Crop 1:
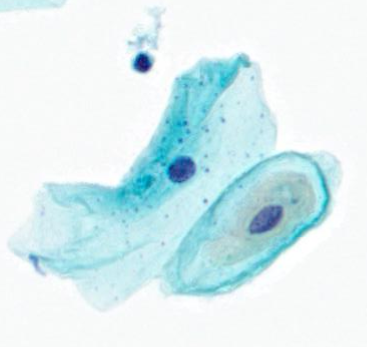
Cervical cytology, Papanicolaou stain.
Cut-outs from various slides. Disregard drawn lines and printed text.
This shows intermediate squamous cell(s).
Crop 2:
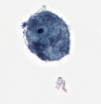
Interpretation: shift in flora suggestive of bacterial vaginosis.
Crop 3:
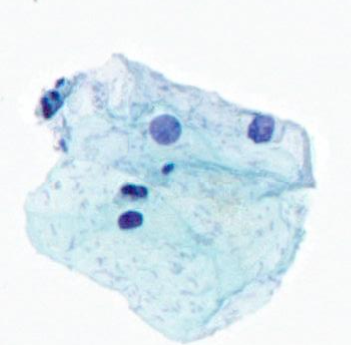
The finding here is intermediate squamous cell(s).
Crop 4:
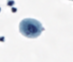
This shows parabasal cell(s).
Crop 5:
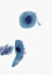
This shows parabasal cell(s).
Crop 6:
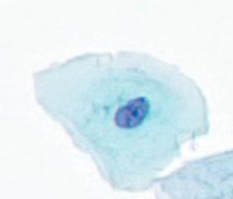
Intermediate squamous cell(s). Category: normal cellular component.
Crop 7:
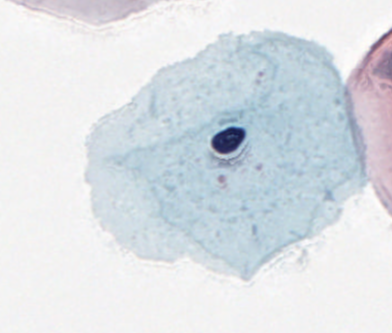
Interpretation: superficial squamous cell(s).
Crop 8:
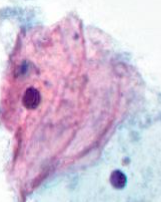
Read as superficial squamous cell(s).